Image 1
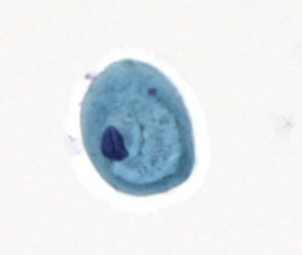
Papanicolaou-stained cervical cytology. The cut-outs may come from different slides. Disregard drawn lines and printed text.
This shows parabasal cell(s).
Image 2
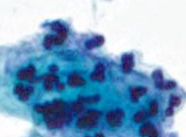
Read as neutrophil(s).
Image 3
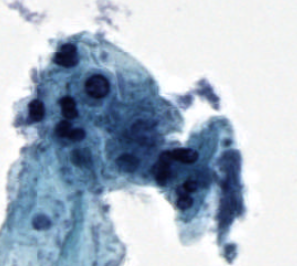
This shows intermediate squamous cell(s).
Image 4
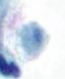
Interpretation: Trichomonas vaginalis.
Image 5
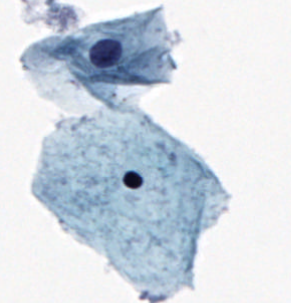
Read as Gardnerella vaginalis.
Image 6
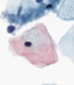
Seen here: superficial squamous cell(s) (category: normal cellular component).